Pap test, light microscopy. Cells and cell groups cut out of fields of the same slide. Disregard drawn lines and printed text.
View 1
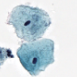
This shows superficial squamous cell(s).
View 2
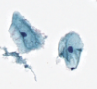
This shows superficial squamous cell(s).
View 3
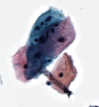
The finding here is superficial squamous cell(s).
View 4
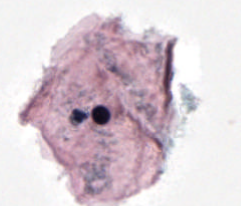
Superficial squamous cell(s). Category: normal cellular component.